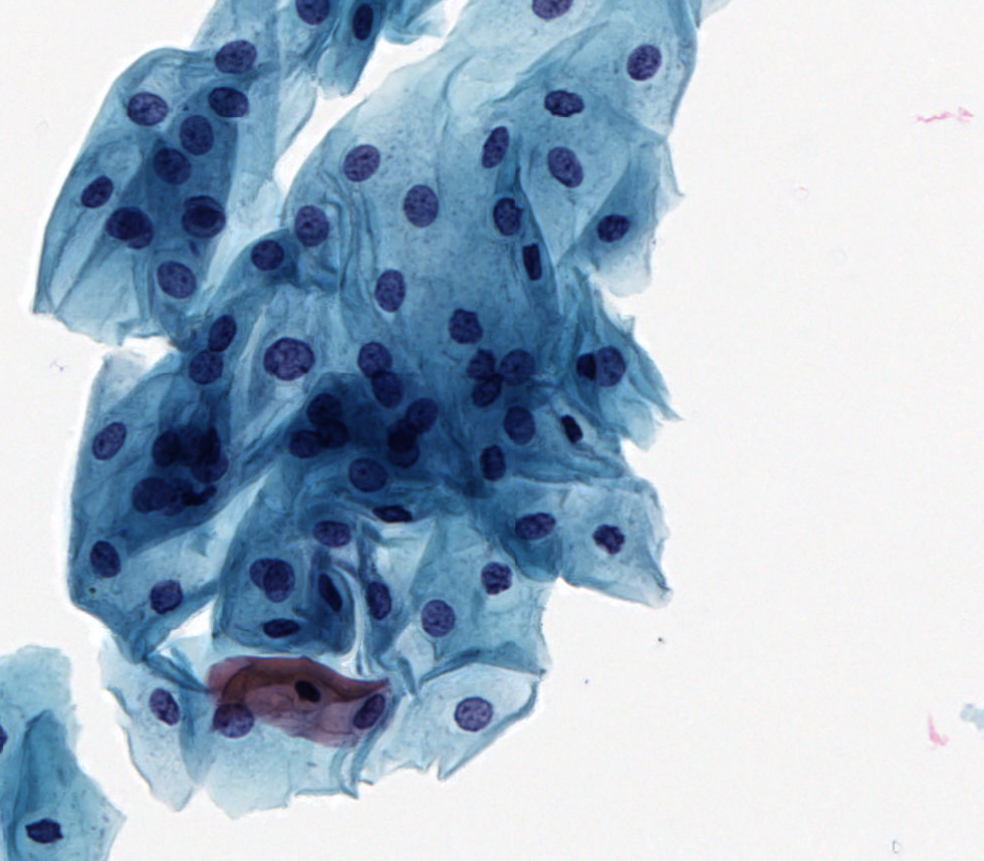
Cervical Pap test under the microscope.
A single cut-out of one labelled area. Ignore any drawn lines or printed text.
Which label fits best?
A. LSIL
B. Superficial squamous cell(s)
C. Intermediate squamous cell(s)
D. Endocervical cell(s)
C. Intermediate squamous cell(s)